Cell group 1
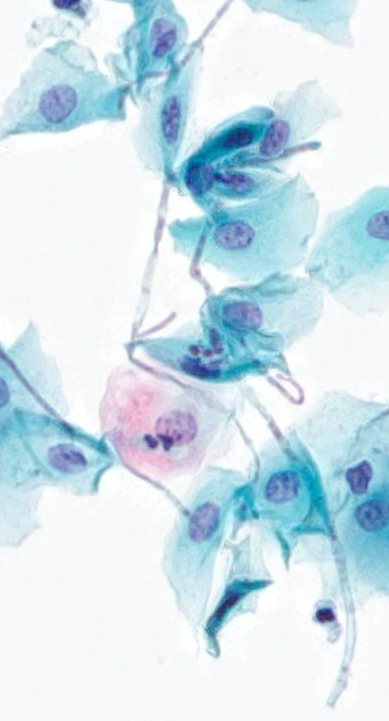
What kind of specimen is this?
Pap test, light microscopy.
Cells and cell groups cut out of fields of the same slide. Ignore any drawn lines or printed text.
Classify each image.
Interpretation: Candida spp.
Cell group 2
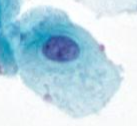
Read as intermediate squamous cell(s).
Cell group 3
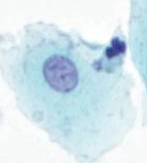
Read as intermediate squamous cell(s).
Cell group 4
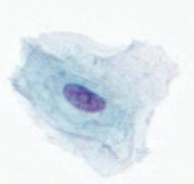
Seen here: intermediate squamous cell(s) (category: normal cellular component).
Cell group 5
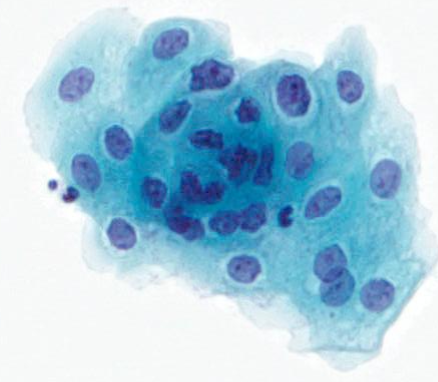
Intermediate squamous cell(s). Category: normal cellular component.